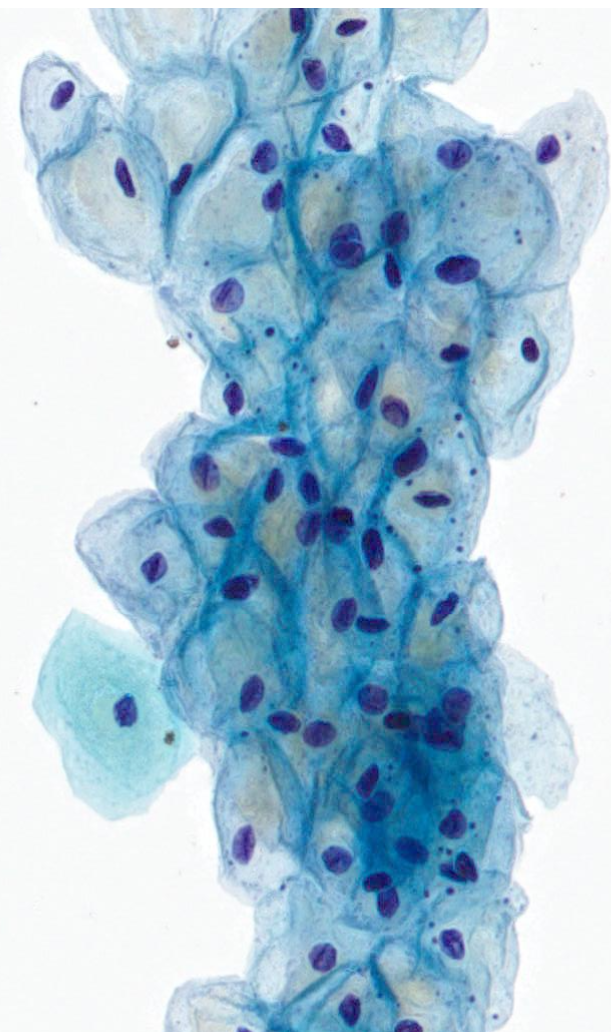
Pap test, light microscopy.
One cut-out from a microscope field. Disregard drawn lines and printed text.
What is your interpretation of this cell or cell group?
Interpretation: intermediate squamous cell(s).